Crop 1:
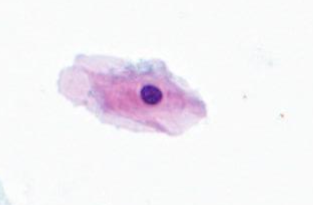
Cervical Pap test under the microscope.
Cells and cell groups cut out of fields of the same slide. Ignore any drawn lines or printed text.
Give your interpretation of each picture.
Superficial squamous cell(s). Category: normal cellular component.
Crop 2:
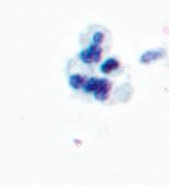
Interpretation: neutrophil(s).
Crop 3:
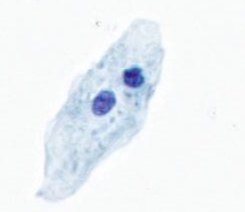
Intermediate squamous cell(s).
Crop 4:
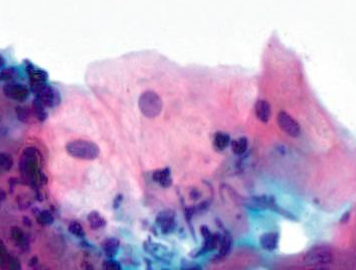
Read as superficial squamous cell(s).
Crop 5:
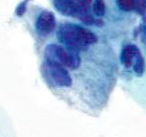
This shows endocervical cell(s).
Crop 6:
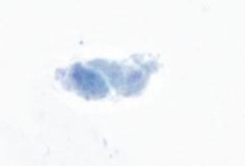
Seen here: Trichomonas vaginalis (category: organism).